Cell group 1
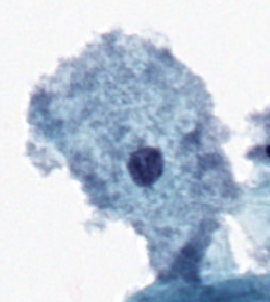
Cervical Pap test under the microscope.
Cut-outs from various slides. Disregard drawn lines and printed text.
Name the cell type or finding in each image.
The finding here is Gardnerella vaginalis (shift in flora suggestive of bacterial vaginosis).
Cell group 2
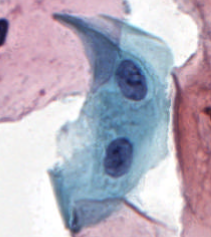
Intermediate squamous cell(s).
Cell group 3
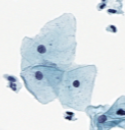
Read as intermediate squamous cell(s).
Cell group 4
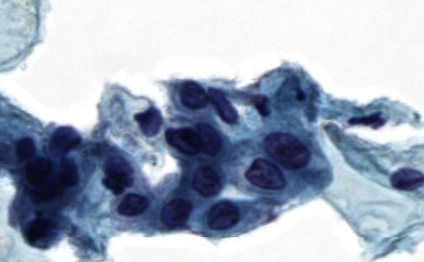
Low-grade squamous intraepithelial lesion (LSIL).
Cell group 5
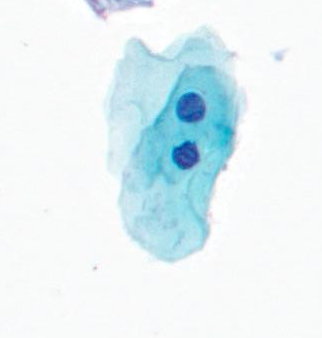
This shows intermediate squamous cell(s).
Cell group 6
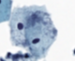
This shows Gardnerella vaginalis (shift in flora suggestive of bacterial vaginosis).